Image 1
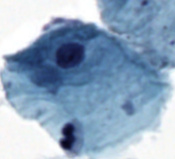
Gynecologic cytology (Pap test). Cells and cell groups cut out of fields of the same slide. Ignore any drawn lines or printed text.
The finding here is intermediate squamous cell(s).
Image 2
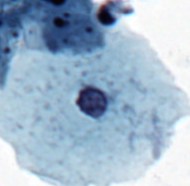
Read as intermediate squamous cell(s).
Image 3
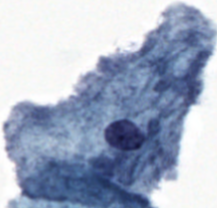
The finding here is intermediate squamous cell(s).
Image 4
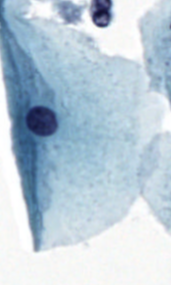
Read as intermediate squamous cell(s).
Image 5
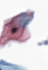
Interpretation: superficial squamous cell(s).